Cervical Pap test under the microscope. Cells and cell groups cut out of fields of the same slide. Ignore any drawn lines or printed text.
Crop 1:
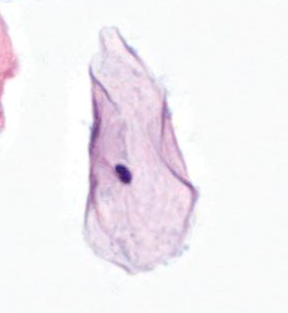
Interpretation: superficial squamous cell(s).
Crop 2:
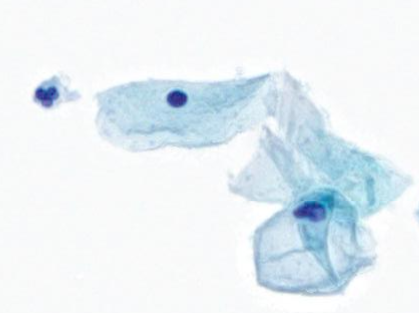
Interpretation: superficial squamous cell(s).
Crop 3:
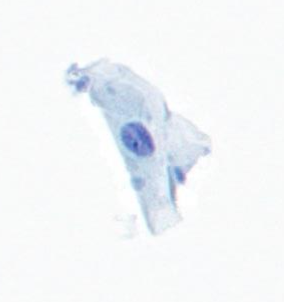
Read as intermediate squamous cell(s).
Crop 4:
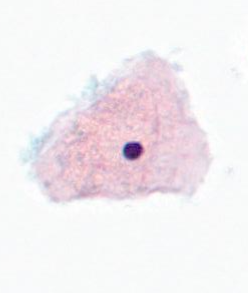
Seen here: superficial squamous cell(s) (category: normal cellular component).
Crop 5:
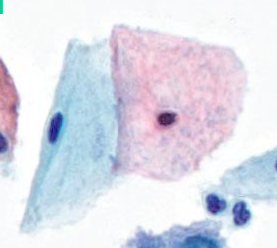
Superficial squamous cell(s). Category: normal cellular component.
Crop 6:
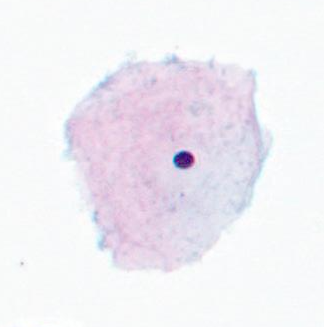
This shows superficial squamous cell(s).